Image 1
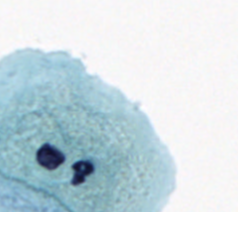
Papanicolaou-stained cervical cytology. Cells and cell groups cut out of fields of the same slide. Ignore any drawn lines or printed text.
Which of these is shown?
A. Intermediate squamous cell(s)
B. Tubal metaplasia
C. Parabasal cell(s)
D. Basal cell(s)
A. Intermediate squamous cell(s)
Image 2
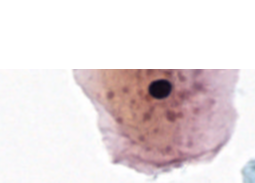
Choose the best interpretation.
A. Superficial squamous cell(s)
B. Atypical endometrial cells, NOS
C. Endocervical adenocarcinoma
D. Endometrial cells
A. Superficial squamous cell(s)
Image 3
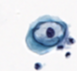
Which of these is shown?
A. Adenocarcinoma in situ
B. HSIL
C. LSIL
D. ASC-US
C. LSIL